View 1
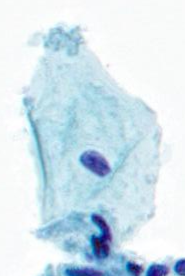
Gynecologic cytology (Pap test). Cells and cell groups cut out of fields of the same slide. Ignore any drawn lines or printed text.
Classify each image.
Seen here: intermediate squamous cell(s) (category: normal cellular component).
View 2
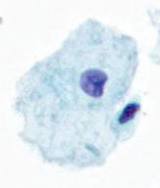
This shows intermediate squamous cell(s).